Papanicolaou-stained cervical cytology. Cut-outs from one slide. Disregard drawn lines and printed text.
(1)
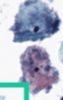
Finding: shift in flora suggestive of bacterial vaginosis
Category: organism
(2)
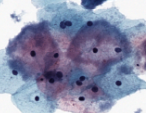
Finding: shift in flora suggestive of bacterial vaginosis
Category: organism
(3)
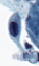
Finding: high-grade squamous intraepithelial lesion (HSIL)
Category: epithelial cell abnormality, squamous
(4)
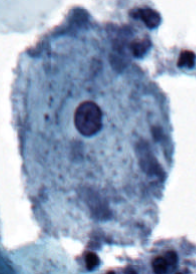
Finding: shift in flora suggestive of bacterial vaginosis
Category: organism